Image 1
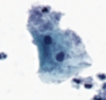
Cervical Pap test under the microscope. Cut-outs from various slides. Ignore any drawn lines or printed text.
Finding: Gardnerella vaginalis (shift in flora suggestive of bacterial vaginosis)
Category: organism
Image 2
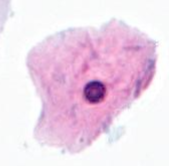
Finding: superficial squamous cell(s)
Category: normal cellular component
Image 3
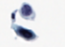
Finding: ASC-H
Category: epithelial cell abnormality, squamous
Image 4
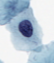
Finding: low-grade squamous intraepithelial lesion (LSIL)
Category: epithelial cell abnormality, squamous
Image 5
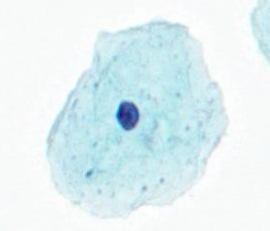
Finding: superficial squamous cell(s)
Category: normal cellular component
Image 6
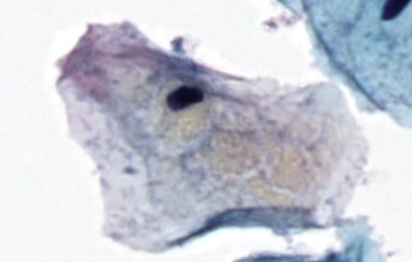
Finding: superficial squamous cell(s)
Category: normal cellular component
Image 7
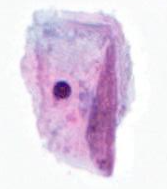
Finding: superficial squamous cell(s)
Category: normal cellular component
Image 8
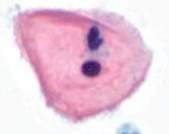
Finding: superficial squamous cell(s)
Category: normal cellular component